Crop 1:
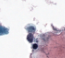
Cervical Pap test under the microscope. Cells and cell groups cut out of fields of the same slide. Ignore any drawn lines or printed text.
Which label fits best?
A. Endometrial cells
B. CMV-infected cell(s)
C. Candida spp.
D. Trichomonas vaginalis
D. Trichomonas vaginalis
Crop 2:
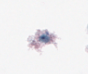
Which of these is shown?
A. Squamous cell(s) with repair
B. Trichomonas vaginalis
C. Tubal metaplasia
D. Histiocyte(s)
B. Trichomonas vaginalis